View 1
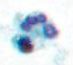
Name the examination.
Pap test, light microscopy.
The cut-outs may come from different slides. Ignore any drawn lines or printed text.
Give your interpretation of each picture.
Interpretation: polymorphonuclear neutrophil(s).
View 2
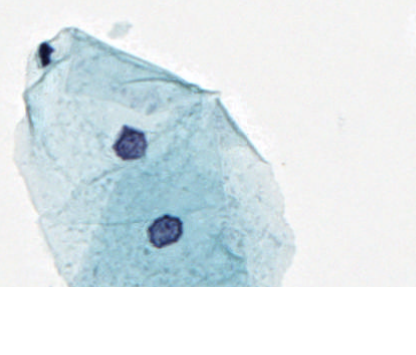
Intermediate squamous cell(s).
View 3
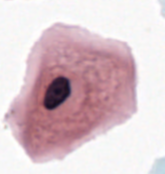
Atypical squamous cells of undetermined significance (ASC-US).
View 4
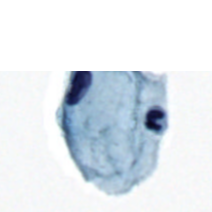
Superficial squamous cell(s).
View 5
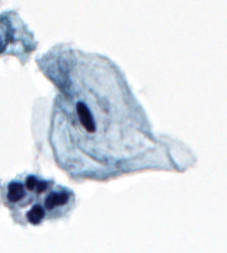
Superficial squamous cell(s).